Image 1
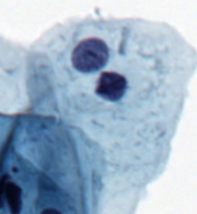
Pap test, light microscopy.
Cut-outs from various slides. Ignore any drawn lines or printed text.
Finding: intermediate squamous cell(s)
Category: normal cellular component
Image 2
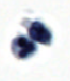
Finding: polymorphonuclear neutrophil(s)
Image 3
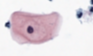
Finding: superficial squamous cell(s)
Category: normal cellular component
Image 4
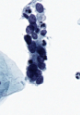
Finding: HSIL
Category: epithelial cell abnormality, squamous
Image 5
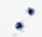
Finding: polymorphonuclear neutrophil(s)
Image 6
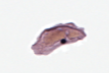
Finding: superficial squamous cell(s)
Category: normal cellular component
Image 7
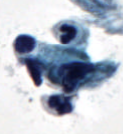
Finding: polymorphonuclear neutrophil(s)
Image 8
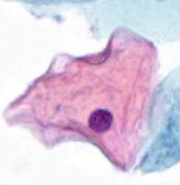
Finding: superficial squamous cell(s)
Category: normal cellular component